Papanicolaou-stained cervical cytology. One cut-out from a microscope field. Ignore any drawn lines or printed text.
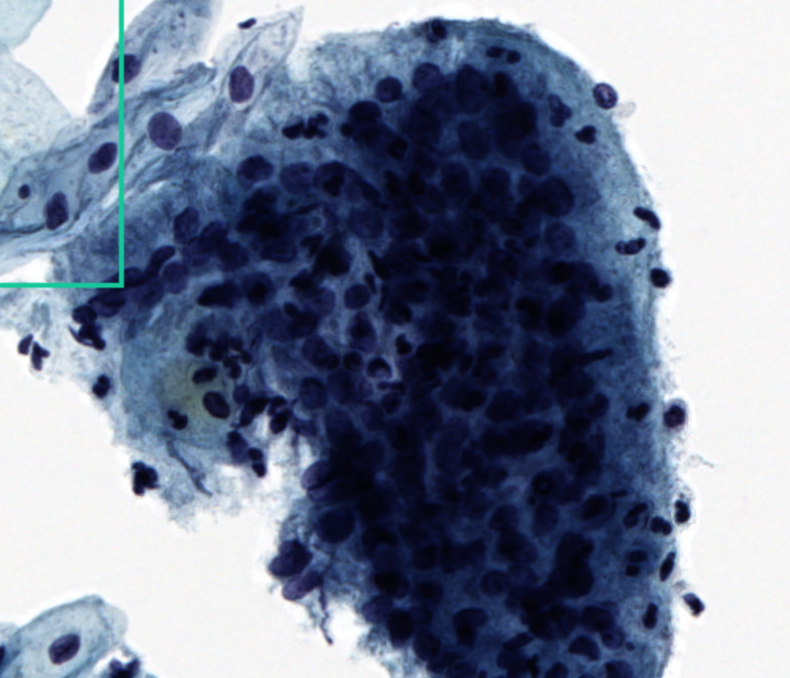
{"finding": "endocervical cell(s)", "category": "normal cellular component"}